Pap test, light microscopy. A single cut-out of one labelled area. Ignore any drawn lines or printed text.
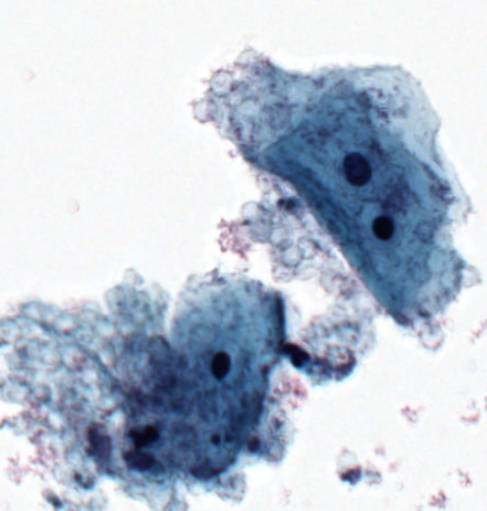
Seen here: superficial squamous cell(s) (category: normal cellular component).